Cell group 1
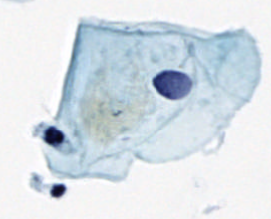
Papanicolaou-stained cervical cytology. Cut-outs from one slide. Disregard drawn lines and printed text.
Finding: intermediate squamous cell(s)
Category: normal cellular component
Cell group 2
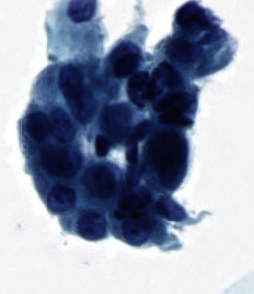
Finding: atypical endocervical cells, NOS
Category: epithelial cell abnormality, glandular
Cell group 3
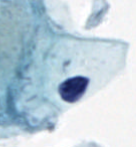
Finding: intermediate squamous cell(s)
Category: normal cellular component
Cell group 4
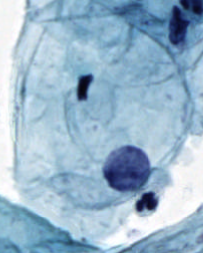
Finding: intermediate squamous cell(s)
Category: normal cellular component
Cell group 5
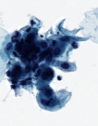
Finding: squamous metaplasia
Category: non-neoplastic finding
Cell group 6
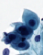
Finding: squamous metaplasia
Category: non-neoplastic finding
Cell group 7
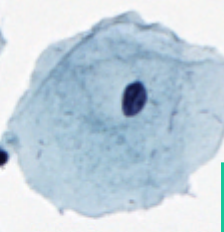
Finding: intermediate squamous cell(s)
Category: normal cellular component
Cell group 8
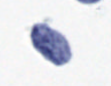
Finding: lymphocyte(s)